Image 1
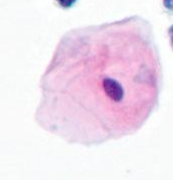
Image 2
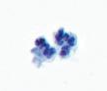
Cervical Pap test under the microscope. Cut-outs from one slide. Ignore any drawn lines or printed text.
{"image_1": "superficial squamous cell(s)", "image_2": "neutrophil(s)"}